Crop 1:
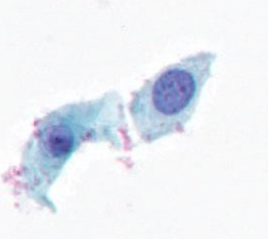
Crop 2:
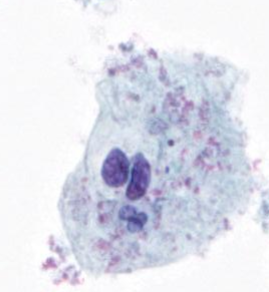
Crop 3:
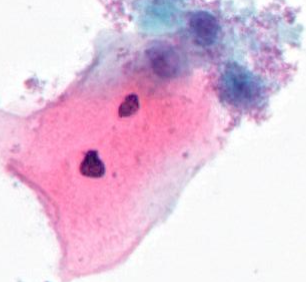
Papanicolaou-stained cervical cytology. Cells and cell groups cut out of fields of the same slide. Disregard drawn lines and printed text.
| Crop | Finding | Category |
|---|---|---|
| 1 | ASC-H | epithelial cell abnormality, squamous |
| 2 | ASC-US | epithelial cell abnormality, squamous |
| 3 | superficial squamous cell(s) | normal cellular component |